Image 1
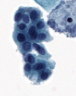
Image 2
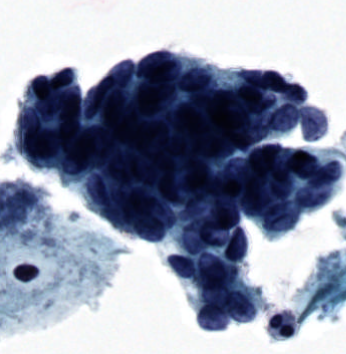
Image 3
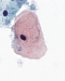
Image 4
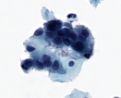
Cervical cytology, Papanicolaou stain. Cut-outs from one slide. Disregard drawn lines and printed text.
Image 1: HSIL
Image 2: endometrial cells
Image 3: superficial squamous cell(s)
Image 4: HSIL